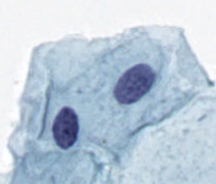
Pap test, light microscopy.
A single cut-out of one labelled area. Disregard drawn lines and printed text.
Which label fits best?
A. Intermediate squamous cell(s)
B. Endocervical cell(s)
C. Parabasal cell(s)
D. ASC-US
A. Intermediate squamous cell(s)